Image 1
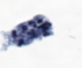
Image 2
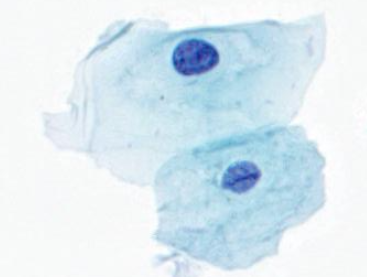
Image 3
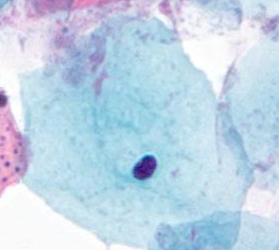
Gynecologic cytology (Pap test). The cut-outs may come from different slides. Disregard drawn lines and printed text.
Image 1: neutrophil(s)
Image 2: intermediate squamous cell(s)
Image 3: superficial squamous cell(s)